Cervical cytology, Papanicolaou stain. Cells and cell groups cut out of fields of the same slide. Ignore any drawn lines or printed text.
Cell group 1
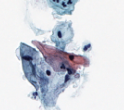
Finding: keratotic change
Category: non-neoplastic finding
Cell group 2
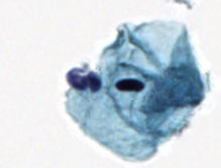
Finding: intermediate squamous cell(s)
Category: normal cellular component
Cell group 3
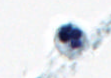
Finding: polymorphonuclear neutrophil(s)
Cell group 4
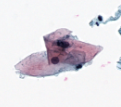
Finding: keratotic change
Category: non-neoplastic finding
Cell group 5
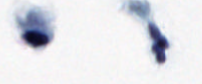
Finding: polymorphonuclear neutrophil(s)
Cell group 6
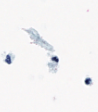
Finding: polymorphonuclear neutrophil(s)
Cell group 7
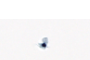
Finding: polymorphonuclear neutrophil(s)
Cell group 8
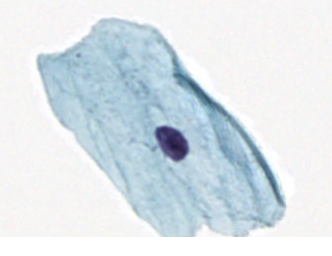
Finding: intermediate squamous cell(s)
Category: normal cellular component